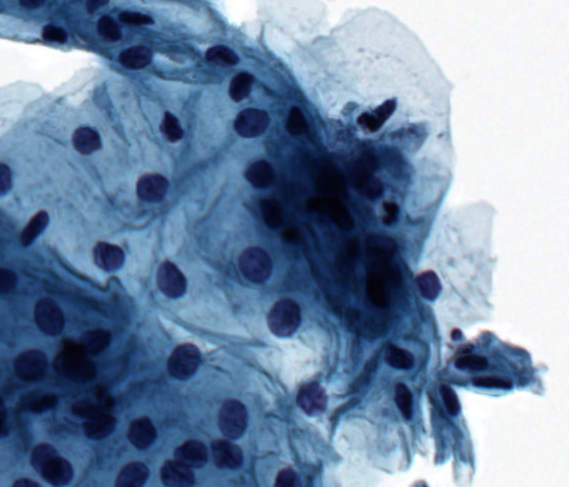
Pap test, light microscopy.
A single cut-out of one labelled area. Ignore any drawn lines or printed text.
Finding: intermediate squamous cell(s)
Category: normal cellular component